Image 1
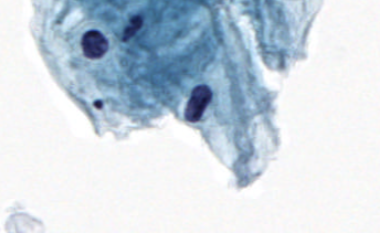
Cervical Pap test under the microscope.
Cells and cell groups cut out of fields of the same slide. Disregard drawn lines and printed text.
Intermediate squamous cell(s). Category: normal cellular component.
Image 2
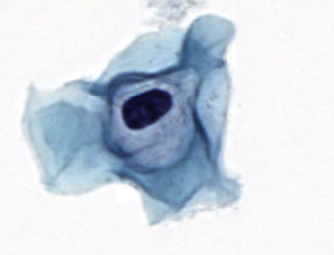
This shows LSIL.
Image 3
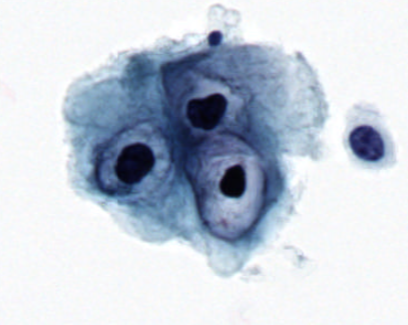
This shows LSIL.
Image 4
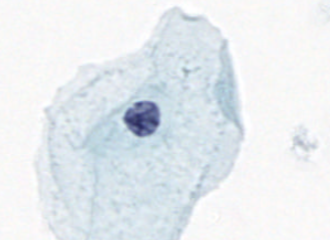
This shows intermediate squamous cell(s).